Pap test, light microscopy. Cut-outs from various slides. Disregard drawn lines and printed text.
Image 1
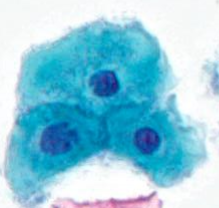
Finding: Gardnerella vaginalis
Category: organism
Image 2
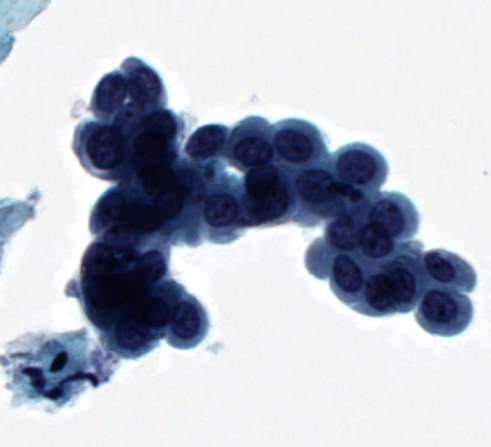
Finding: squamous metaplasia
Category: non-neoplastic finding
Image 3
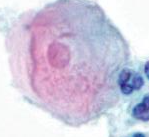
Finding: superficial squamous cell(s)
Category: normal cellular component
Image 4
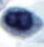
Finding: ASC-H
Category: epithelial cell abnormality, squamous
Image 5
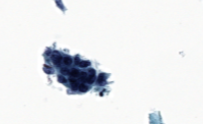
Finding: atypical glandular cells, not otherwise specified (AGC-NOS)
Category: epithelial cell abnormality, glandular
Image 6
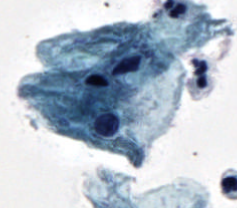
Finding: intermediate squamous cell(s)
Category: normal cellular component